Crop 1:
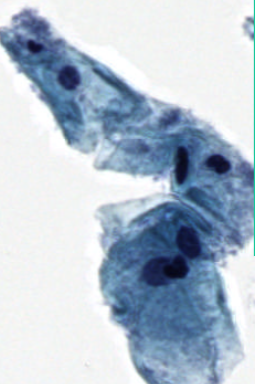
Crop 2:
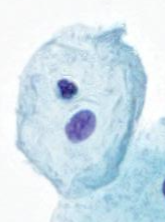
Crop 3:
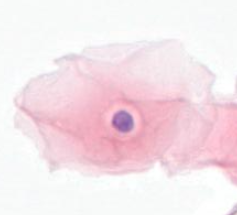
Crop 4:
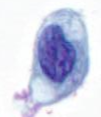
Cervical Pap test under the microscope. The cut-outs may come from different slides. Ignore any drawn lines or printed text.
Crop 1: intermediate squamous cell(s)
Crop 2: intermediate squamous cell(s)
Crop 3: superficial squamous cell(s)
Crop 4: HSIL